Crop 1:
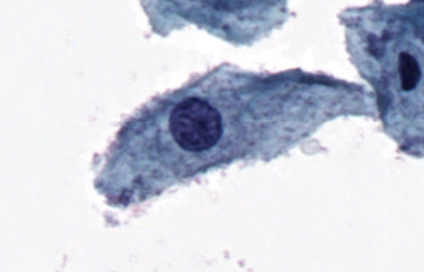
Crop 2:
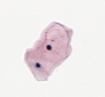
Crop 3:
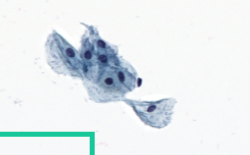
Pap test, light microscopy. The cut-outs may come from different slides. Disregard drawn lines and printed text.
Crop 1: squamous metaplasia
Crop 2: superficial squamous cell(s)
Crop 3: intermediate squamous cell(s)